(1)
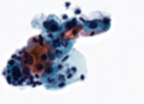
Gynecologic cytology (Pap test).
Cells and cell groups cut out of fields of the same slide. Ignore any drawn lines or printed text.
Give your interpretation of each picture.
The finding here is low-grade squamous intraepithelial lesion (LSIL).
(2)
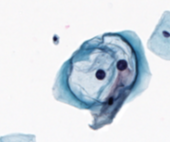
This shows low-grade squamous intraepithelial lesion (LSIL).
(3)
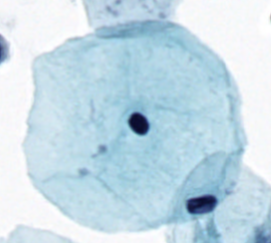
Seen here: superficial squamous cell(s) (category: normal cellular component).
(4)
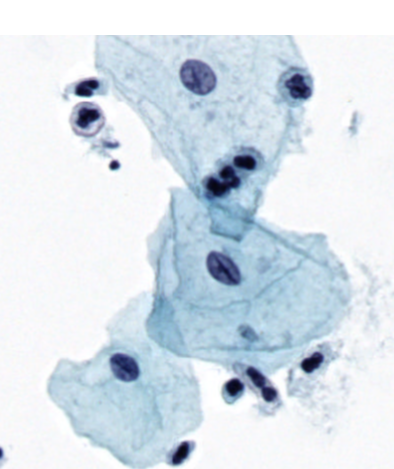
Intermediate squamous cell(s).
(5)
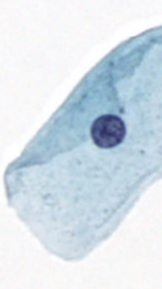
Seen here: intermediate squamous cell(s) (category: normal cellular component).